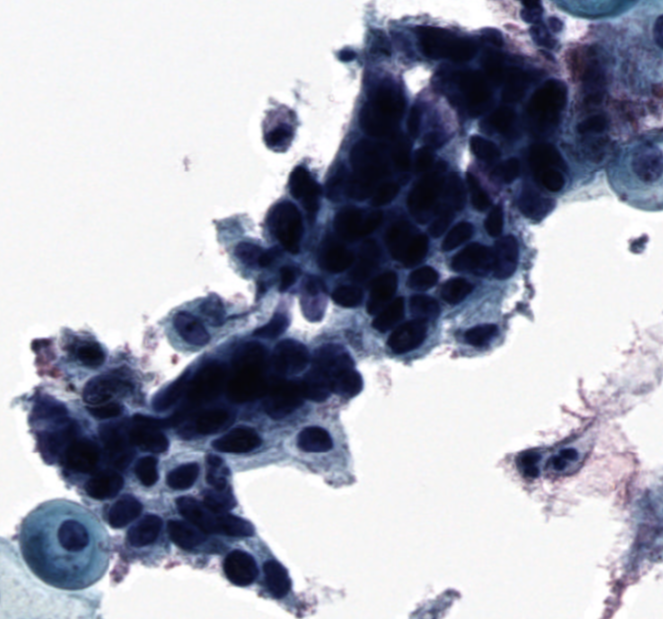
Pap test, light microscopy.
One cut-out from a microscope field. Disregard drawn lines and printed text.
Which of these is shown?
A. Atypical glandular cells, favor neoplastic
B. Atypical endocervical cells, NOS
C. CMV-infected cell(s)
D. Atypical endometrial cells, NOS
B. Atypical endocervical cells, NOS